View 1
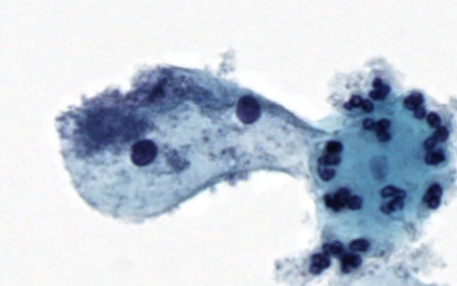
Cervical cytology, Papanicolaou stain.
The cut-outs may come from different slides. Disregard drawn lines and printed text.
Intermediate squamous cell(s).
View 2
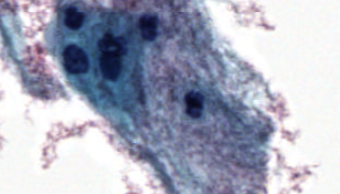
Intermediate squamous cell(s). Category: normal cellular component.
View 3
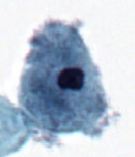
Interpretation: atypical squamous cells of undetermined significance (ASC-US).
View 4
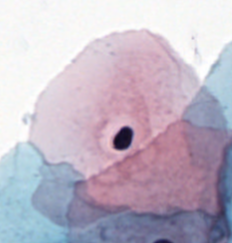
Interpretation: superficial squamous cell(s).